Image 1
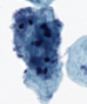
Gynecologic cytology (Pap test).
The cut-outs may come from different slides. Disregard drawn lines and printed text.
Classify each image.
The finding here is shift in flora suggestive of bacterial vaginosis.
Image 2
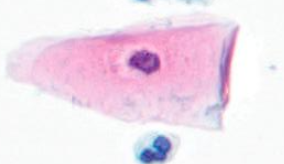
This shows superficial squamous cell(s).
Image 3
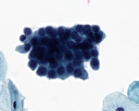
Endocervical cell(s). Category: normal cellular component.
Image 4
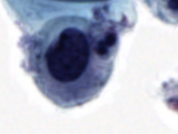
Read as HSIL.
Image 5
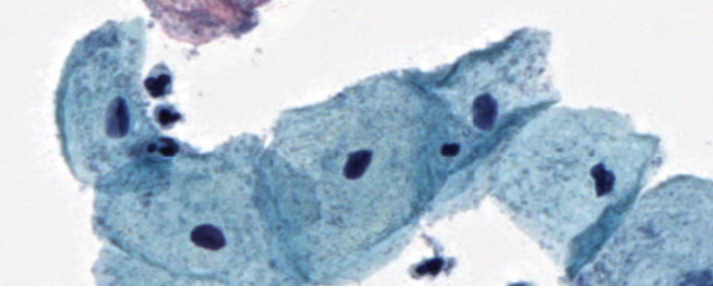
Interpretation: intermediate squamous cell(s).